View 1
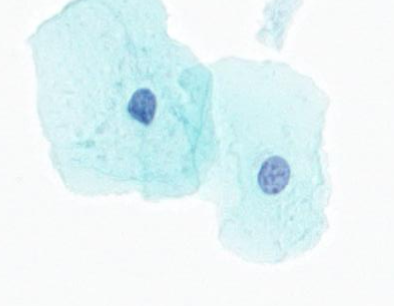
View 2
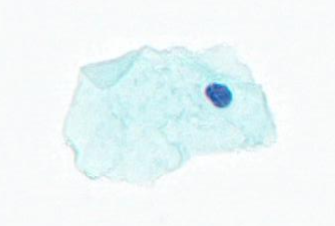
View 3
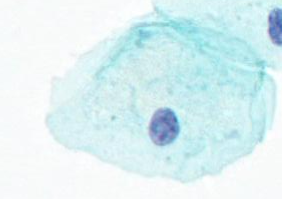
Cervical Pap test under the microscope.
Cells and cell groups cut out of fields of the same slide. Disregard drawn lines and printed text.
View 1: intermediate squamous cell(s)
View 2: superficial squamous cell(s)
View 3: intermediate squamous cell(s)